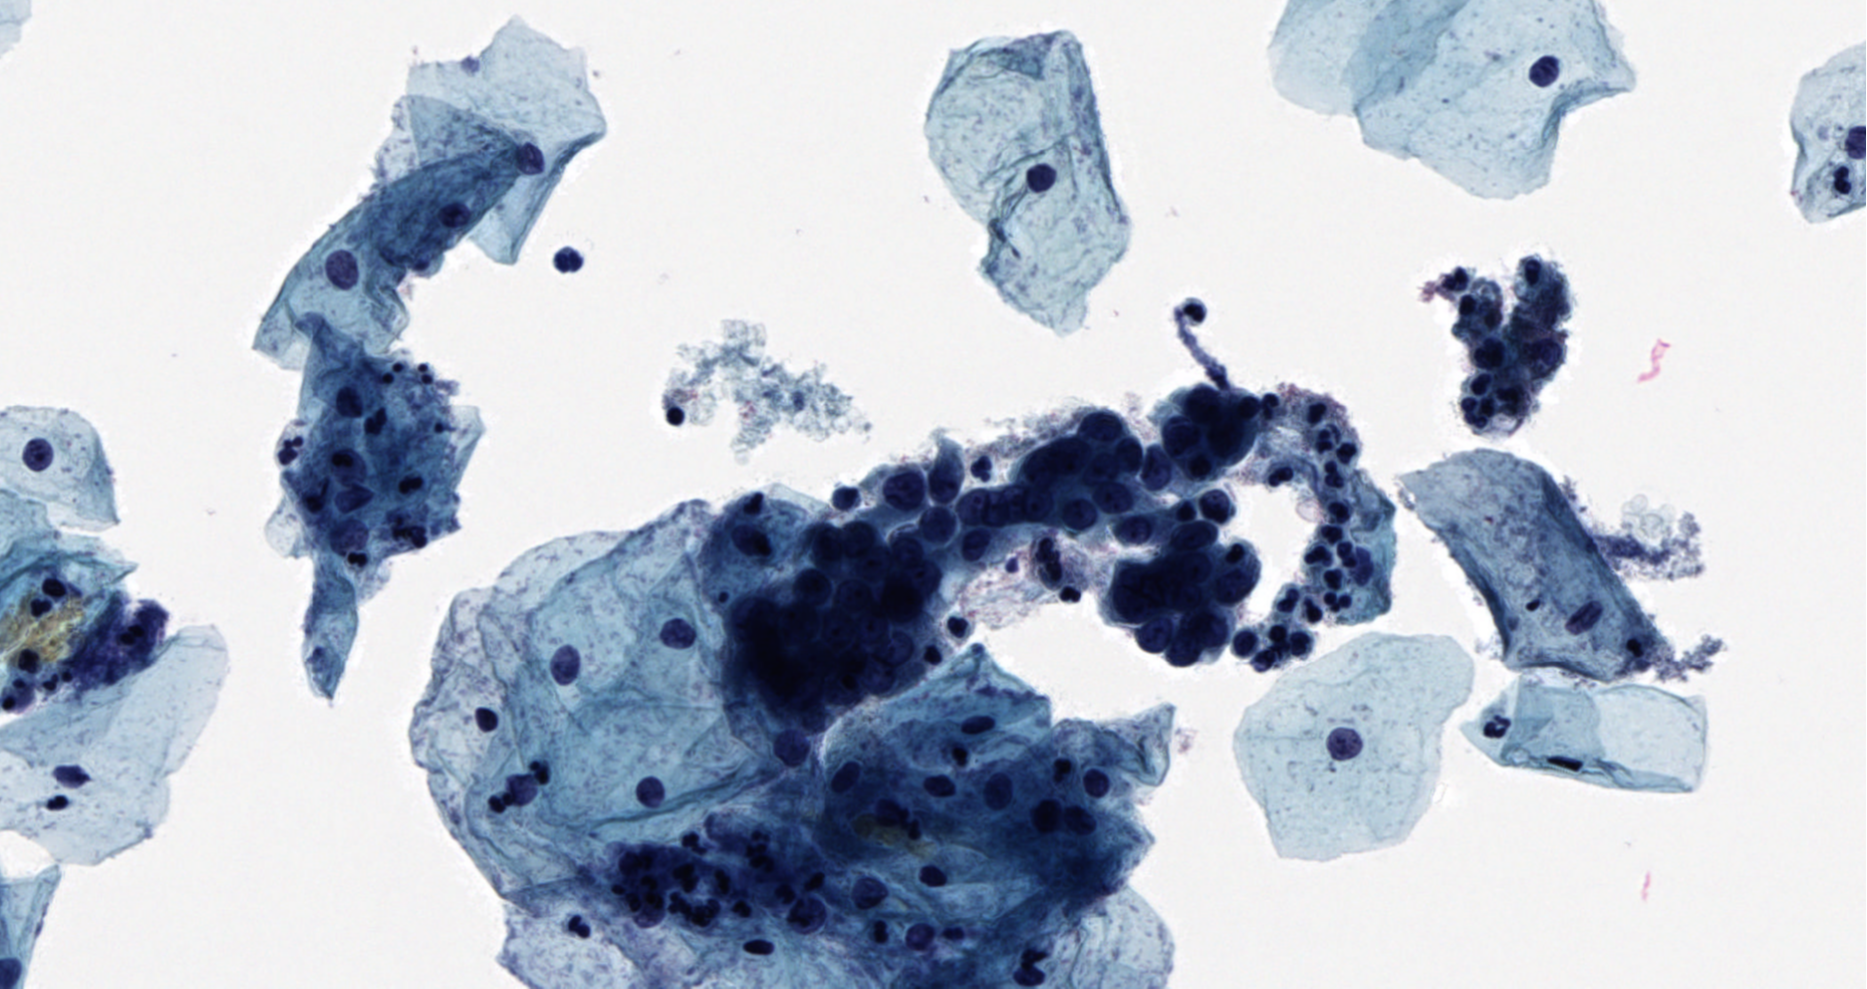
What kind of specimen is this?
Gynecologic cytology (Pap test).
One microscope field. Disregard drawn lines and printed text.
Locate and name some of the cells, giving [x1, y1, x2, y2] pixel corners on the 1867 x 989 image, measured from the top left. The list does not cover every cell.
Intermediate squamous cell(s) at [0, 600, 299, 856]
Intermediate squamous cell(s) at [0, 379, 160, 557]
Intermediate squamous cell(s) at [232, 17, 634, 439]
Squamous metaplasia at [697, 355, 1334, 755]
Intermediate squamous cell(s) at [884, 0, 1202, 322]
Intermediate squamous cell(s) at [1242, 0, 1696, 226]
Shift in flora suggestive of bacterial vaginosis at [1391, 432, 1775, 737]